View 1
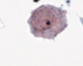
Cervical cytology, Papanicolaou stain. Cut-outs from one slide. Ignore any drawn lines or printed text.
Finding: superficial squamous cell(s)
Category: normal cellular component
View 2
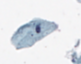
Finding: intermediate squamous cell(s)
Category: normal cellular component
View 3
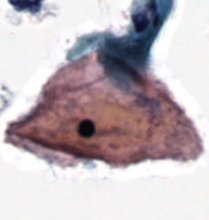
Finding: superficial squamous cell(s)
Category: normal cellular component
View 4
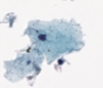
Finding: intermediate squamous cell(s)
Category: normal cellular component
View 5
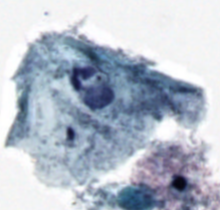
Finding: intermediate squamous cell(s)
Category: normal cellular component
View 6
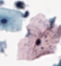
Finding: superficial squamous cell(s)
Category: normal cellular component
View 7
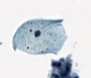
Finding: superficial squamous cell(s)
Category: normal cellular component
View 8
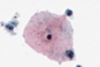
Finding: superficial squamous cell(s)
Category: normal cellular component